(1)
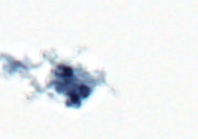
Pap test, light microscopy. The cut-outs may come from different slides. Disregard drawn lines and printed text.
{"finding": "neutrophil(s)"}
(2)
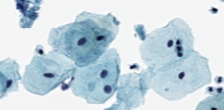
{"finding": "intermediate squamous cell(s)", "category": "normal cellular component"}
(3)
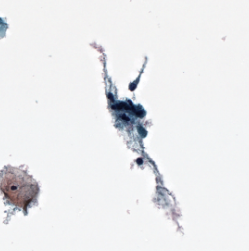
{"finding": "Candida spp.", "category": "organism"}